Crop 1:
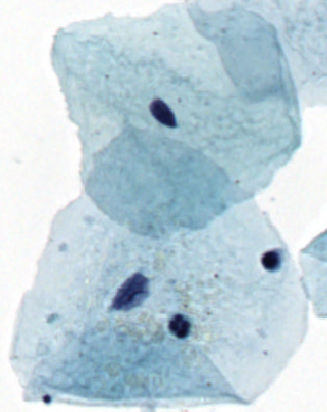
Papanicolaou-stained cervical cytology.
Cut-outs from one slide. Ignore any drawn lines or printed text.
This shows superficial squamous cell(s).
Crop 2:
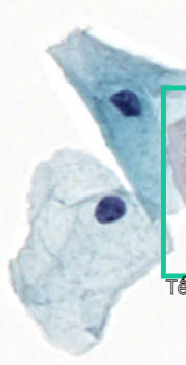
Seen here: intermediate squamous cell(s) (category: normal cellular component).
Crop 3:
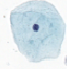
Superficial squamous cell(s).
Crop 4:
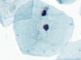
Read as intermediate squamous cell(s).
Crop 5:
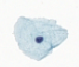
Read as intermediate squamous cell(s).